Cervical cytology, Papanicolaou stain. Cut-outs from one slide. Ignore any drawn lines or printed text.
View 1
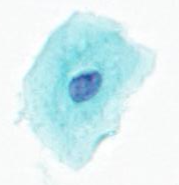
Intermediate squamous cell(s).
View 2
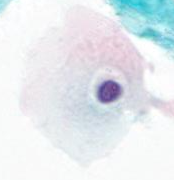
Squamous cell(s) with a perinuclear halo.
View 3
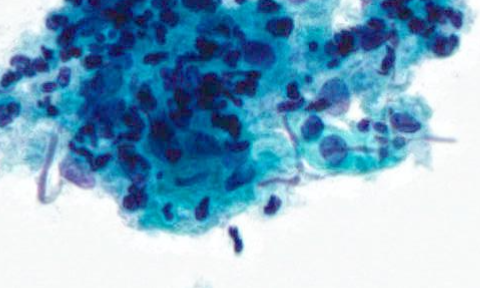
Read as fungal organisms morphologically consistent with Candida spp.
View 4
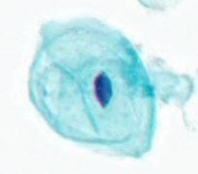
The finding here is intermediate squamous cell(s).
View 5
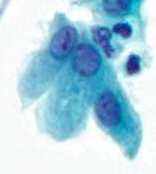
Seen here: endocervical glandular cell(s) (category: normal cellular component).
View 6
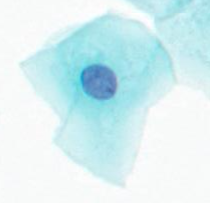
Read as intermediate squamous cell(s).
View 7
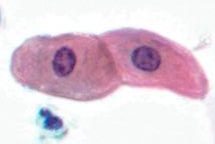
Seen here: squamous metaplasia (category: non-neoplastic finding).
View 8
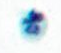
The finding here is neutrophil(s).